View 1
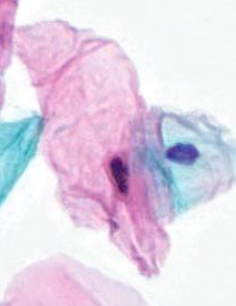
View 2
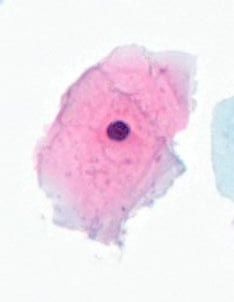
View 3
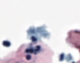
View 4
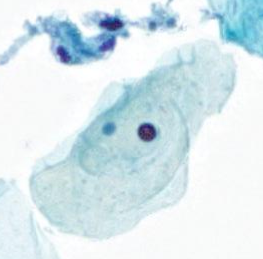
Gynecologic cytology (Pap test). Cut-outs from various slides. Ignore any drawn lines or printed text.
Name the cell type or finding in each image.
View 1: superficial squamous cell(s)
View 2: superficial squamous cell(s)
View 3: Trichomonas vaginalis
View 4: superficial squamous cell(s)